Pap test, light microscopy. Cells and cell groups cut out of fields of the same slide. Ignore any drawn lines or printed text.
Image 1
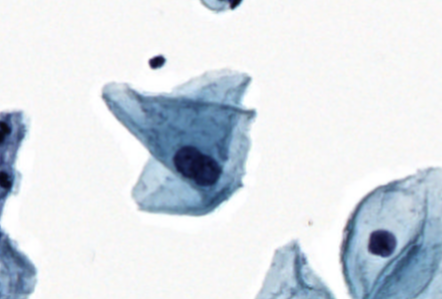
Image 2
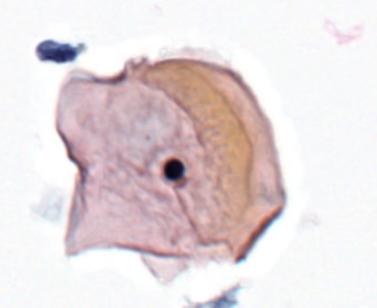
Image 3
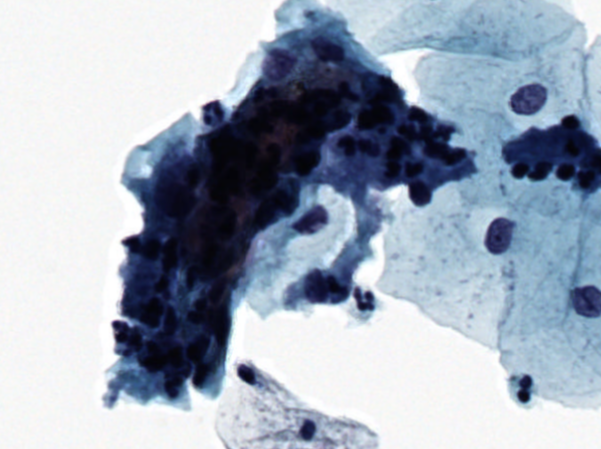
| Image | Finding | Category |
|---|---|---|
| 1 | ASC-US | epithelial cell abnormality, squamous |
| 2 | superficial squamous cell(s) | normal cellular component |
| 3 | lower uterine segment cells | normal cellular component |